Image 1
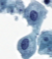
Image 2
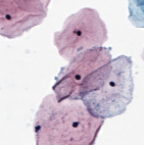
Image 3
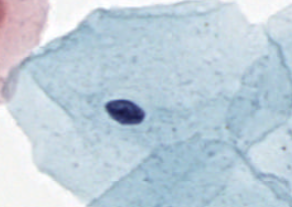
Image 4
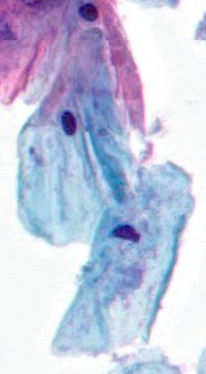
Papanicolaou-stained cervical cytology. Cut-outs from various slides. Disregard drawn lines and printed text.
{"image_1": "squamous metaplasia", "image_2": "superficial squamous cell(s)", "image_3": "intermediate squamous cell(s)", "image_4": "superficial squamous cell(s)"}